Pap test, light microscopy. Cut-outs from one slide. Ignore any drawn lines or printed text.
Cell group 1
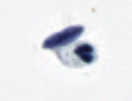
Interpretation: neutrophil(s).
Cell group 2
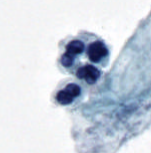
The finding here is neutrophil(s).
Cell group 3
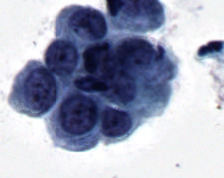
Atypical glandular cells, favor neoplastic (AGC-FN). Category: epithelial cell abnormality, glandular.